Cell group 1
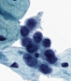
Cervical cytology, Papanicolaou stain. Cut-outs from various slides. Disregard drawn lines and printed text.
{"finding": "HSIL", "category": "epithelial cell abnormality, squamous"}
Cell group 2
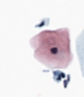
{"finding": "superficial squamous cell(s)", "category": "normal cellular component"}